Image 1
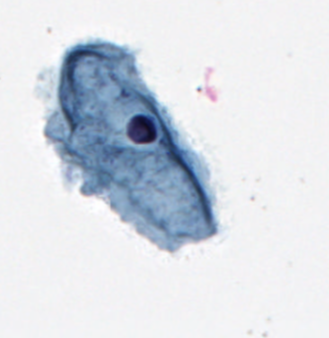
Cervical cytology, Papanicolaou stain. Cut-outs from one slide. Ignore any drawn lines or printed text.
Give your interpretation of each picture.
Read as intermediate squamous cell(s).
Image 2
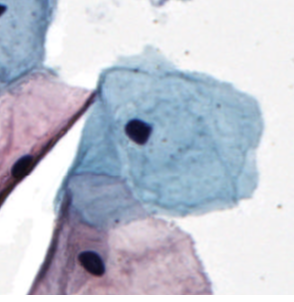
Interpretation: superficial squamous cell(s).
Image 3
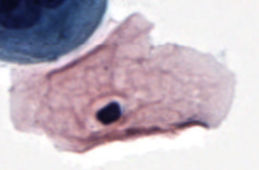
Interpretation: superficial squamous cell(s).
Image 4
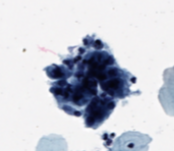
This shows endocervical cell(s).